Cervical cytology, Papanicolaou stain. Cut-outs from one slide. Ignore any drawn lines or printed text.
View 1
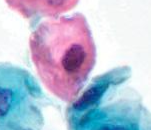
This shows keratotic change.
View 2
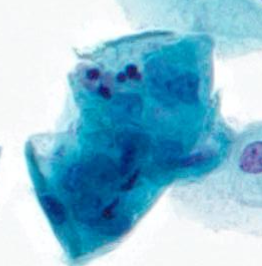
This shows squamous metaplasia.
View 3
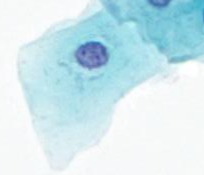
Intermediate squamous cell(s).
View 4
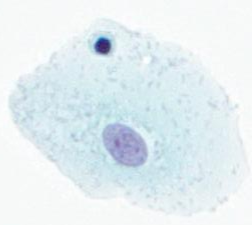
This shows squamous cell(s) with a perinuclear halo.
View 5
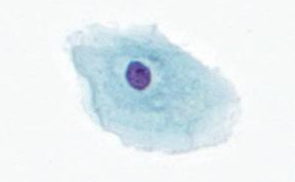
This shows intermediate squamous cell(s).